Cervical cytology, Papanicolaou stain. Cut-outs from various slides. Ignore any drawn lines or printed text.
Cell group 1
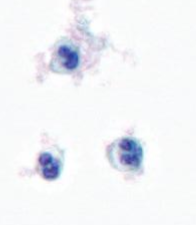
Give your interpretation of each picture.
This shows polymorphonuclear neutrophil(s).
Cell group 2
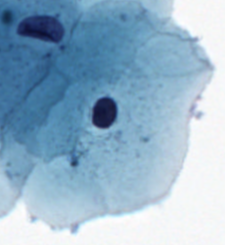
Read as intermediate squamous cell(s).
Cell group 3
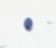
The finding here is Trichomonas vaginalis.